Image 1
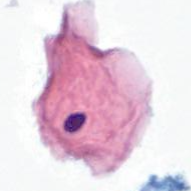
Gynecologic cytology (Pap test).
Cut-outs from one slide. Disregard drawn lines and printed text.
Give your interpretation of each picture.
This shows superficial squamous cell(s).
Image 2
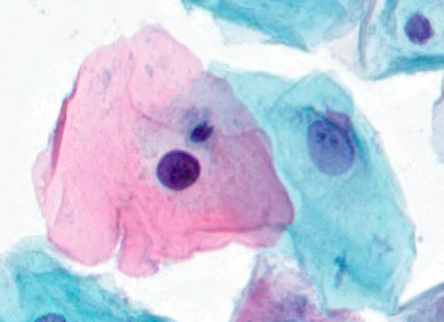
The finding here is superficial squamous cell(s).
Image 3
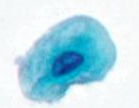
Interpretation: intermediate squamous cell(s).
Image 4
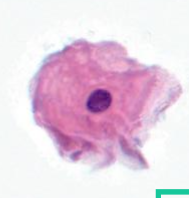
Interpretation: superficial squamous cell(s).
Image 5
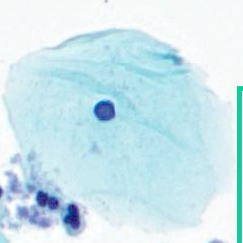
Seen here: superficial squamous cell(s) (category: normal cellular component).
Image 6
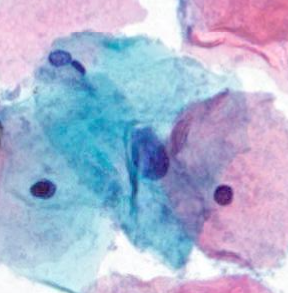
Read as superficial squamous cell(s).
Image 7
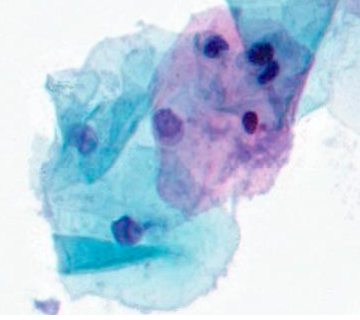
The finding here is intermediate squamous cell(s).
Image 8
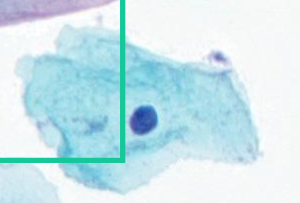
Seen here: intermediate squamous cell(s) (category: normal cellular component).